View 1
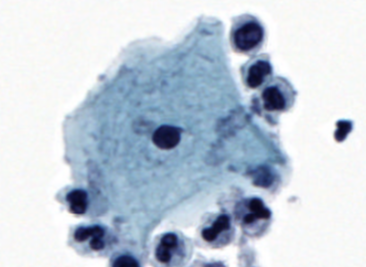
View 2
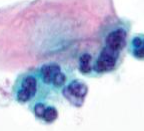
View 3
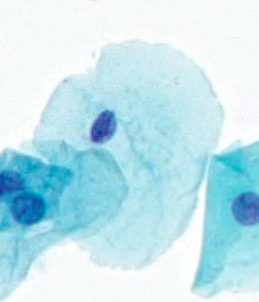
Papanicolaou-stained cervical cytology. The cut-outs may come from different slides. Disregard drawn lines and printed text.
View 1: superficial squamous cell(s)
View 2: neutrophil(s)
View 3: intermediate squamous cell(s)